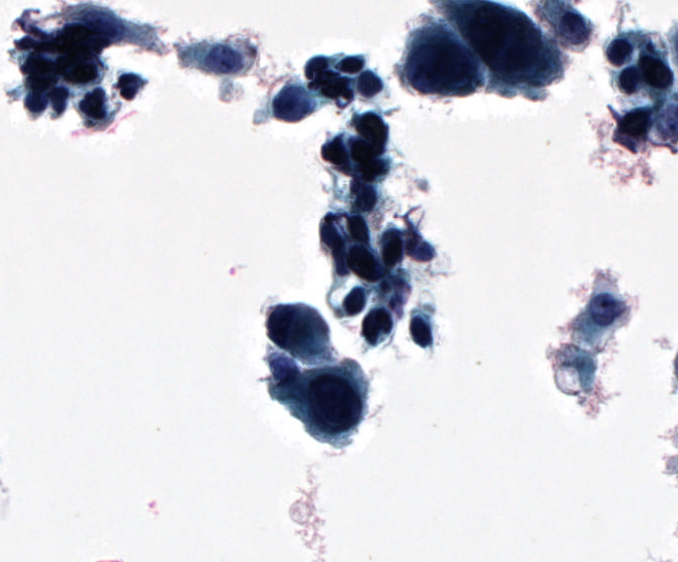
Gynecologic cytology (Pap test).
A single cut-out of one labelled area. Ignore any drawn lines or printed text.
Finding: squamous cell carcinoma (SCC)
Category: epithelial cell abnormality, squamous